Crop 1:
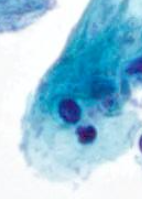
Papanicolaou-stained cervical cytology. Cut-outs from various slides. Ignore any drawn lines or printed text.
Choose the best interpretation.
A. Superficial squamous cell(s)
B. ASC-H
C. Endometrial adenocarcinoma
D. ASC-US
A. Superficial squamous cell(s)
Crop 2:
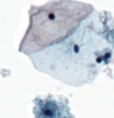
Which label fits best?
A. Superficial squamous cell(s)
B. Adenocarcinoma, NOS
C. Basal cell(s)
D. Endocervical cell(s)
A. Superficial squamous cell(s)